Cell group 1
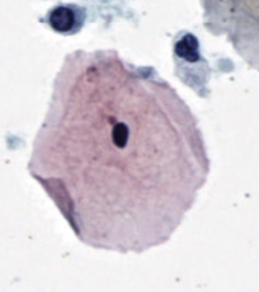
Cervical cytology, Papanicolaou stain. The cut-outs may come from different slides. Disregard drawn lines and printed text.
{"finding": "superficial squamous cell(s)", "category": "normal cellular component"}
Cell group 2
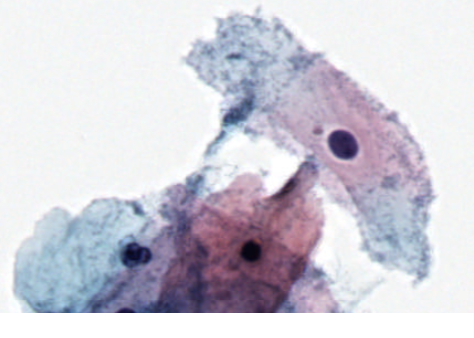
{"finding": "superficial squamous cell(s)", "category": "normal cellular component"}
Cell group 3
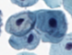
{"finding": "parabasal cell(s)", "category": "normal cellular component"}
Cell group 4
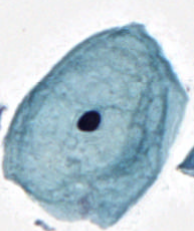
{"finding": "superficial squamous cell(s)", "category": "normal cellular component"}